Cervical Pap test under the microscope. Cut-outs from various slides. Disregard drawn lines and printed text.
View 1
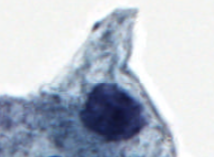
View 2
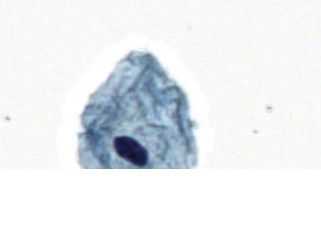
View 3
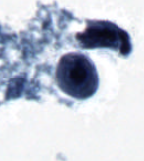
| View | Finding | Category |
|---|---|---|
| 1 | atypical squamous cells, cannot exclude HSIL (ASC-H) | epithelial cell abnormality, squamous |
| 2 | intermediate squamous cell(s) | normal cellular component |
| 3 | basal cell(s) | normal cellular component |